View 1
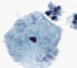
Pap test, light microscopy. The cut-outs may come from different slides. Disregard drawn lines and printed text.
This shows Gardnerella vaginalis (shift in flora suggestive of bacterial vaginosis).
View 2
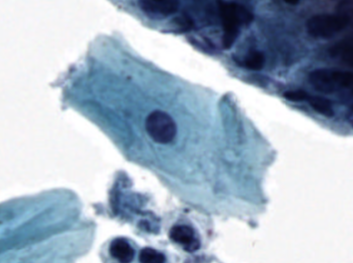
This shows intermediate squamous cell(s).
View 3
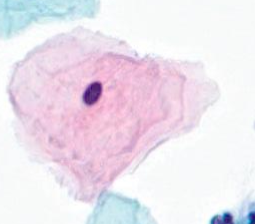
Seen here: superficial squamous cell(s) (category: normal cellular component).
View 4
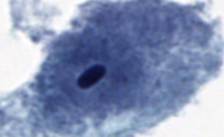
Seen here: Gardnerella vaginalis (shift in flora suggestive of bacterial vaginosis) (category: organism).
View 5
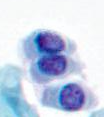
This shows endocervical cell(s).
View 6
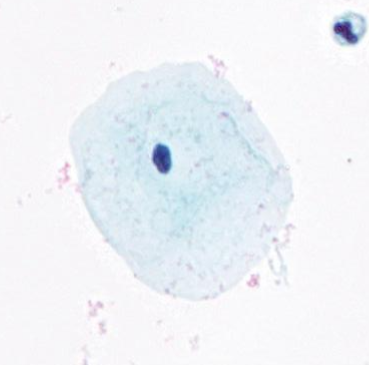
The finding here is superficial squamous cell(s).